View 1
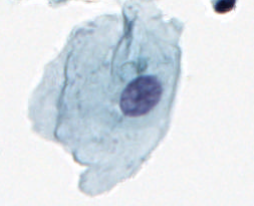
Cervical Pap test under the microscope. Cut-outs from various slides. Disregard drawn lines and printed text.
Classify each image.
Seen here: intermediate squamous cell(s) (category: normal cellular component).
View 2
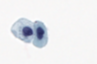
Low-grade squamous intraepithelial lesion (LSIL).
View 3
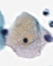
Superficial squamous cell(s). Category: normal cellular component.
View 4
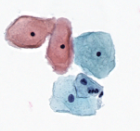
Interpretation: superficial squamous cell(s).
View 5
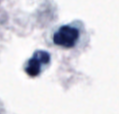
Read as neutrophil(s).